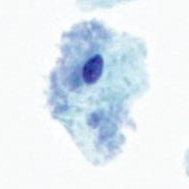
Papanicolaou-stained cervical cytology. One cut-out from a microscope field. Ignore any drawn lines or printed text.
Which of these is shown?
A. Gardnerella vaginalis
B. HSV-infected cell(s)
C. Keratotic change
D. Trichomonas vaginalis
A. Gardnerella vaginalis